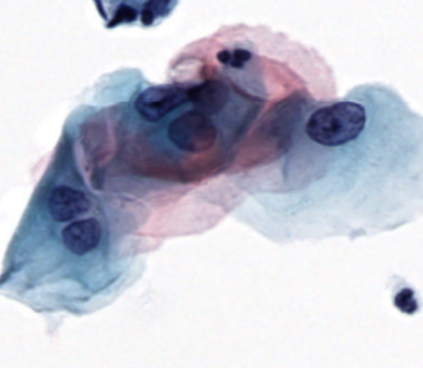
Cervical Pap test under the microscope.
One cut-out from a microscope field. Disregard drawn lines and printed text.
The finding here is LSIL.